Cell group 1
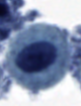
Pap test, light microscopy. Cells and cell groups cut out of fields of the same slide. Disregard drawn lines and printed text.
Parabasal cell(s).
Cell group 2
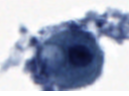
Parabasal cell(s).